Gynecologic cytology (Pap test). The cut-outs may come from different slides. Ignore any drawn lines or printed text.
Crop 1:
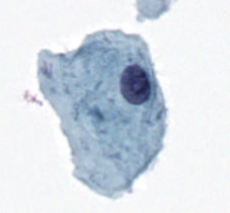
Intermediate squamous cell(s).
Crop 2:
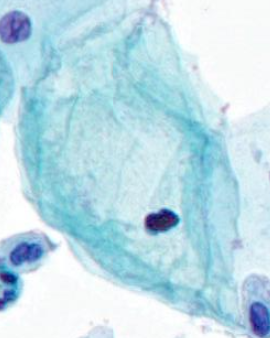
Seen here: superficial squamous cell(s) (category: normal cellular component).
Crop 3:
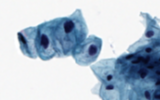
The finding here is LSIL.